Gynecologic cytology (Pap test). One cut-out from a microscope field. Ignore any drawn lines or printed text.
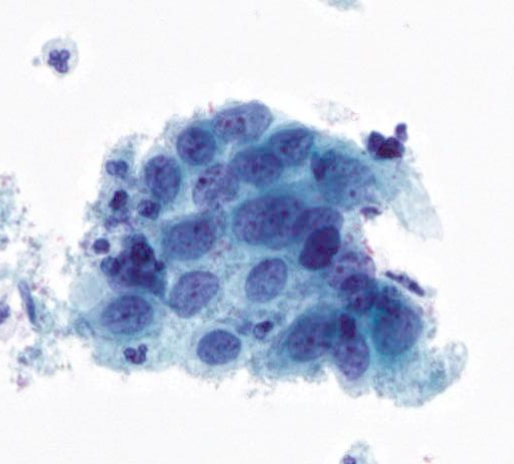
Seen here: ASC-H (category: epithelial cell abnormality, squamous).